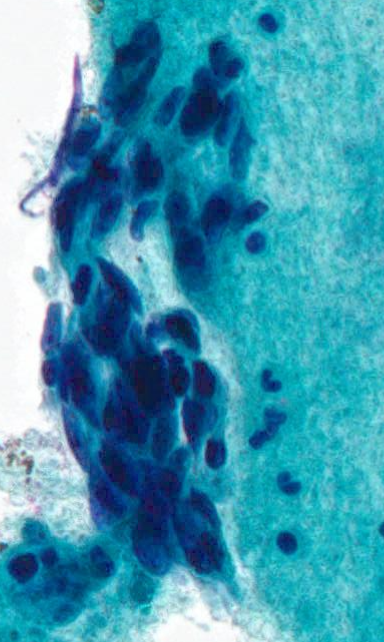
Pap test, light microscopy.
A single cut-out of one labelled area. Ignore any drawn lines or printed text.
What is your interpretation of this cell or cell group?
This shows atypical squamous cells, cannot exclude HSIL (ASC-H).